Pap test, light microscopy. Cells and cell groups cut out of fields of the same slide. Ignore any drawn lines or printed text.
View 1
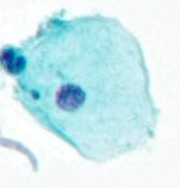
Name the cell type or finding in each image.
This shows intermediate squamous cell(s).
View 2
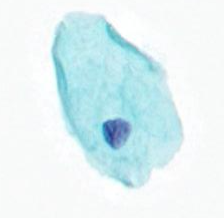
Seen here: intermediate squamous cell(s) (category: normal cellular component).
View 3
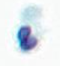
This shows neutrophil(s).
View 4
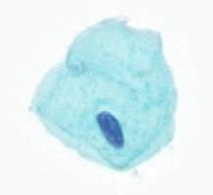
This shows intermediate squamous cell(s).
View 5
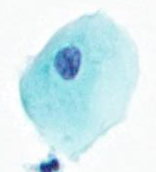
The finding here is intermediate squamous cell(s).
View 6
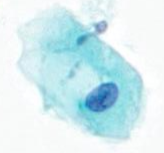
Intermediate squamous cell(s).
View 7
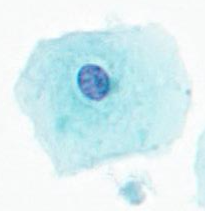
The finding here is intermediate squamous cell(s).
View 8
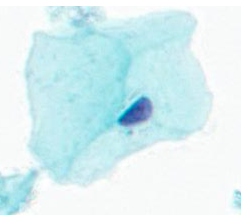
Intermediate squamous cell(s). Category: normal cellular component.